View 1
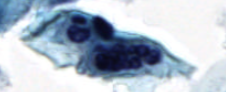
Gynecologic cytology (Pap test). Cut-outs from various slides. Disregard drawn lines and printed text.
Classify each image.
Seen here: ASC-H (category: epithelial cell abnormality, squamous).
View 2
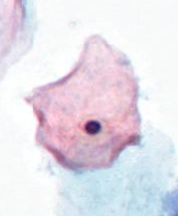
Read as superficial squamous cell(s).
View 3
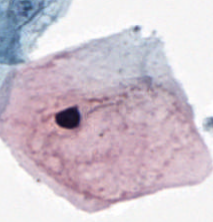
Seen here: superficial squamous cell(s) (category: normal cellular component).
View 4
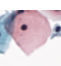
The finding here is superficial squamous cell(s).
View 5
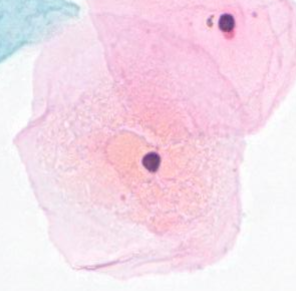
Superficial squamous cell(s).
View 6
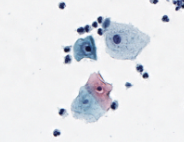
The finding here is squamous cell(s) with a perinuclear halo.
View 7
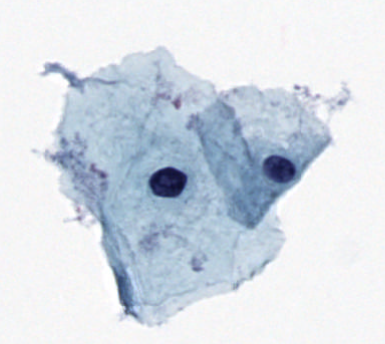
The finding here is intermediate squamous cell(s).
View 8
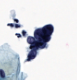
Seen here: high-grade squamous intraepithelial lesion (HSIL) (category: epithelial cell abnormality, squamous).